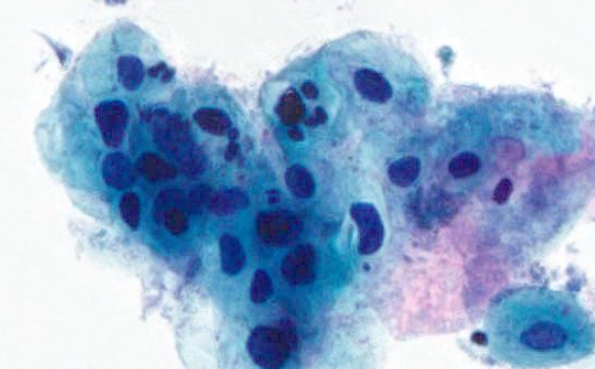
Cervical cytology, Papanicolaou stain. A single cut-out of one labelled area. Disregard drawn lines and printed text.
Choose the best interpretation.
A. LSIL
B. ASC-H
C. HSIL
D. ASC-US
A. LSIL